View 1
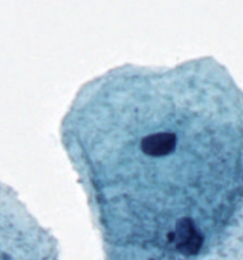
Papanicolaou-stained cervical cytology.
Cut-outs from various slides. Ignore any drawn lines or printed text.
This shows superficial squamous cell(s).
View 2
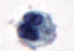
Interpretation: polymorphonuclear neutrophil(s).
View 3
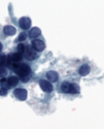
The finding here is endometrial cells.
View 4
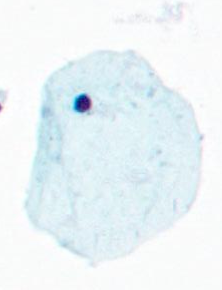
Seen here: superficial squamous cell(s) (category: normal cellular component).
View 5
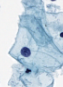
Seen here: intermediate squamous cell(s) (category: normal cellular component).